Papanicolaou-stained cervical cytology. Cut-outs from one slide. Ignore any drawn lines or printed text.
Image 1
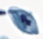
Interpretation: ASC-US.
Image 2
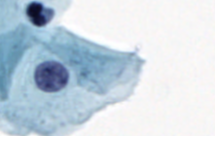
The finding here is intermediate squamous cell(s).
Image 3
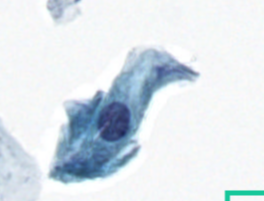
This shows intermediate squamous cell(s).
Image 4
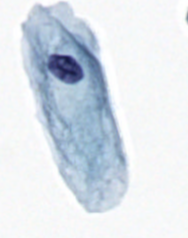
Interpretation: intermediate squamous cell(s).
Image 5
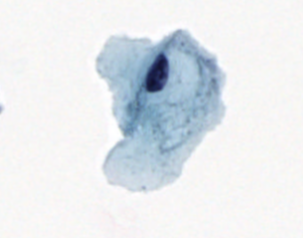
This shows intermediate squamous cell(s).
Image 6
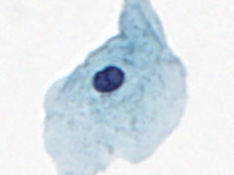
This shows intermediate squamous cell(s).
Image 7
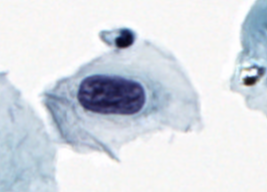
Seen here: low-grade squamous intraepithelial lesion (LSIL) (category: epithelial cell abnormality, squamous).
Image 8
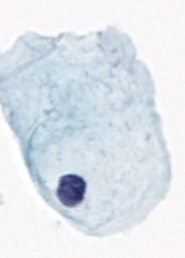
Intermediate squamous cell(s). Category: normal cellular component.